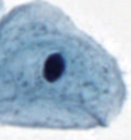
Pap test, light microscopy.
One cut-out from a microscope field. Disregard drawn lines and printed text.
Finding: superficial squamous cell(s)
Category: normal cellular component